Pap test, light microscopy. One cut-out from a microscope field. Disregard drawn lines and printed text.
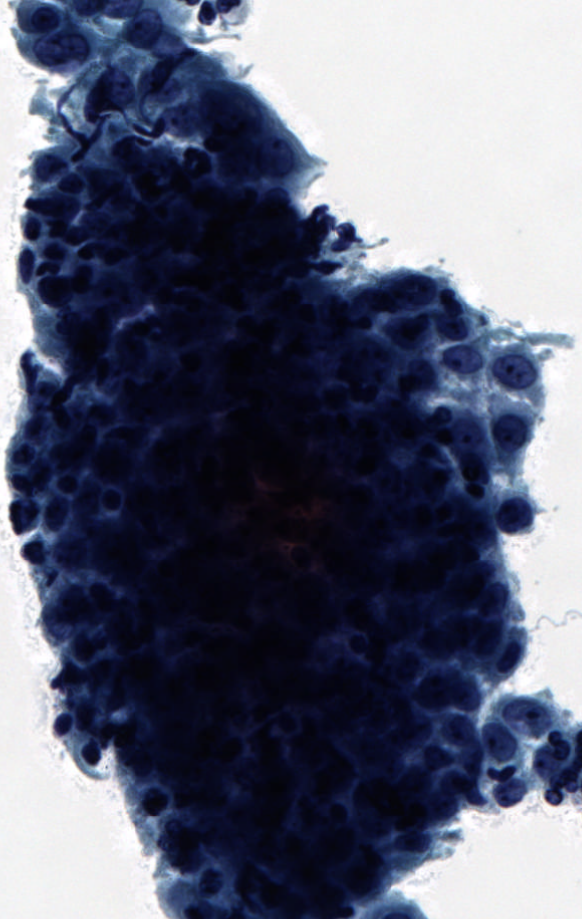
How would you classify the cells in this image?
Read as endometrial cells.